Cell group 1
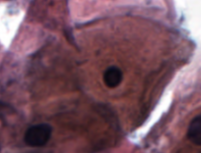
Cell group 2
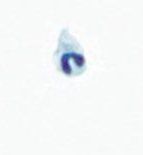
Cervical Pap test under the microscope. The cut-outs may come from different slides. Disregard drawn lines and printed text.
Cell group 1: superficial squamous cell(s)
Cell group 2: polymorphonuclear neutrophil(s)